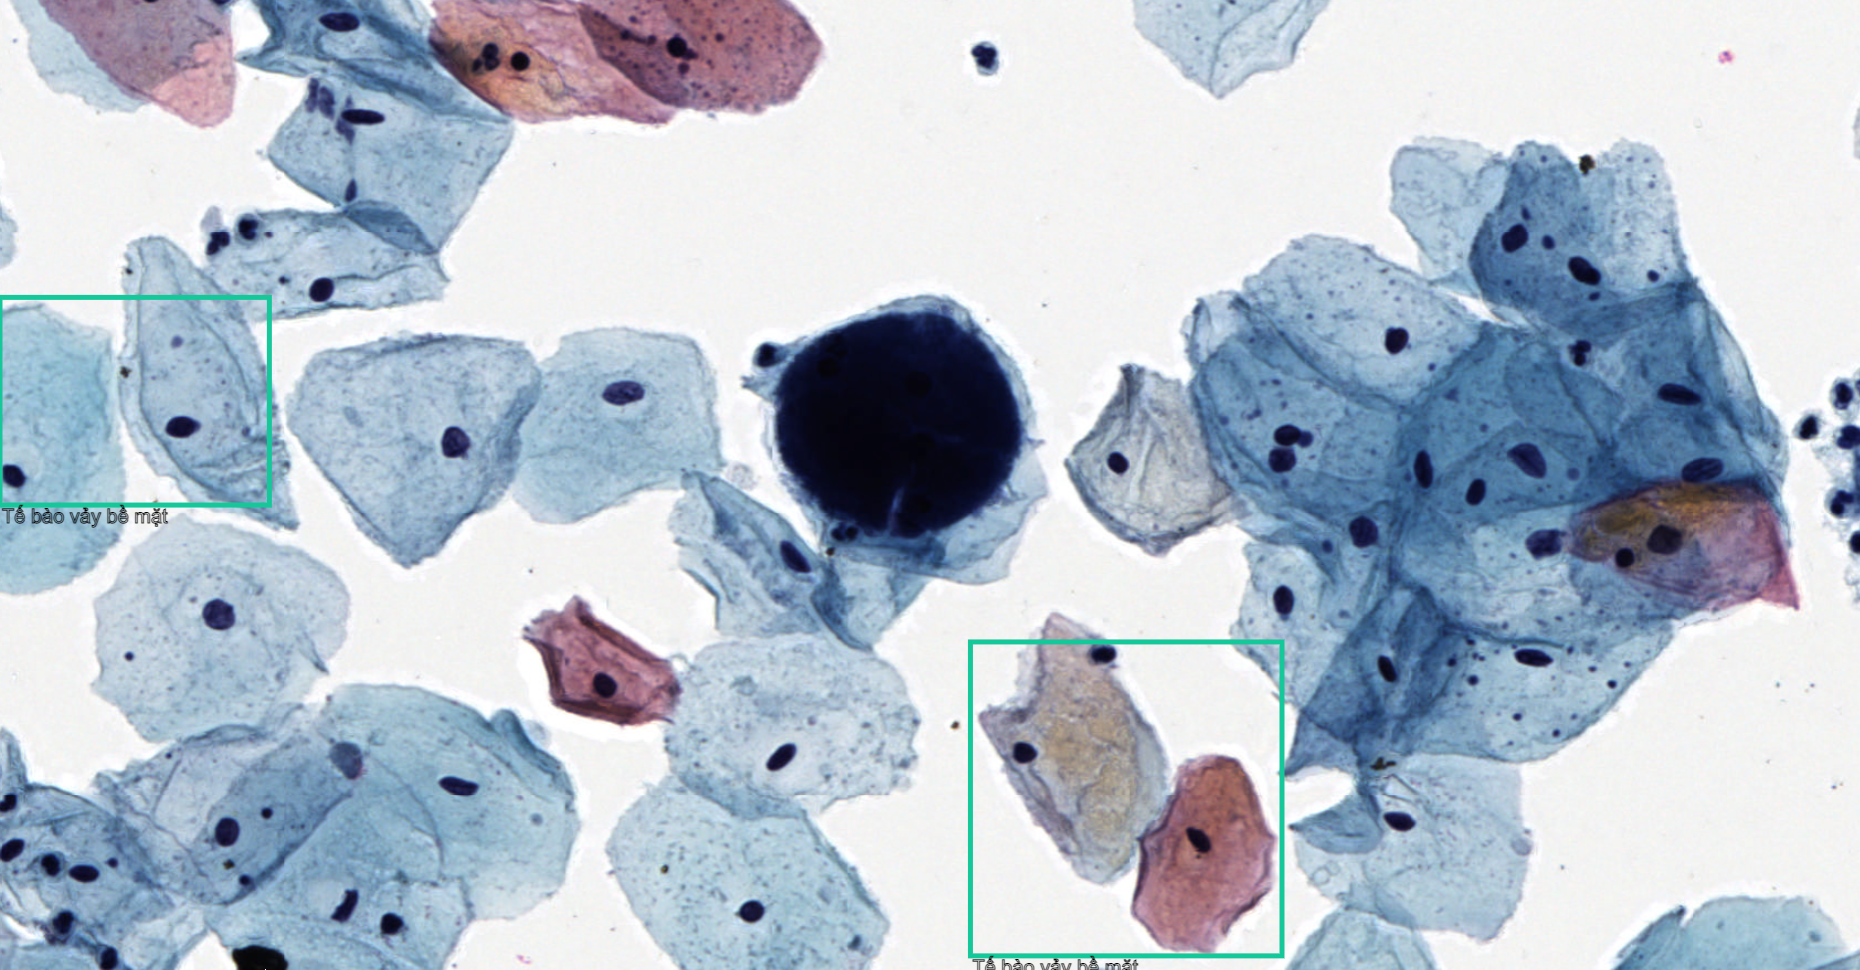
Papanicolaou-stained cervical cytology.
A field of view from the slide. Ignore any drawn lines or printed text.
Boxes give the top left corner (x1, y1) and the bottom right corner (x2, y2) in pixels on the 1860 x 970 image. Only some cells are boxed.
- x1=64, y1=540, x2=328, y2=710: intermediate squamous cell(s)
- x1=300, y1=337, x2=694, y2=543: intermediate squamous cell(s)
- x1=446, y1=0, x2=815, y2=125: superficial squamous cell(s)
- x1=661, y1=637, x2=909, y2=949: superficial squamous cell(s)
- x1=970, y1=642, x2=1282, y2=956: superficial squamous cell(s)
- x1=1310, y1=769, x2=1523, y2=925: superficial squamous cell(s)
- x1=1804, y1=363, x2=1858, y2=592: polymorphonuclear neutrophil(s)